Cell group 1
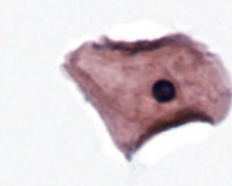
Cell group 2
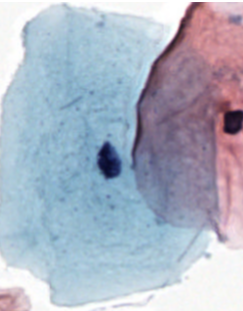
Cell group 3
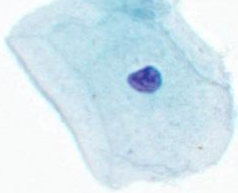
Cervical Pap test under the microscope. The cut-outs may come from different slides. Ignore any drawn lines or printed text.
Cell group 1: superficial squamous cell(s)
Cell group 2: superficial squamous cell(s)
Cell group 3: intermediate squamous cell(s)